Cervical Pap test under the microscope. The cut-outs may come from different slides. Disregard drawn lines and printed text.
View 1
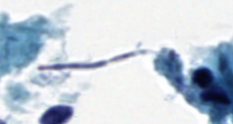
Candida spp.
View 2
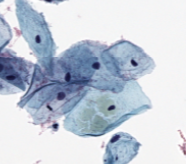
This shows intermediate squamous cell(s).
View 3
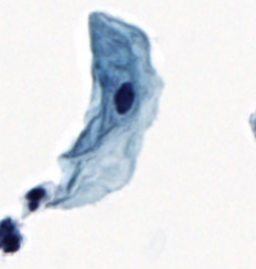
Intermediate squamous cell(s). Category: normal cellular component.
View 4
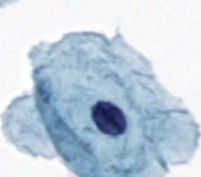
Read as intermediate squamous cell(s).
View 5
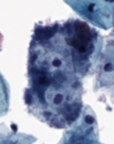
Gardnerella vaginalis (shift in flora suggestive of bacterial vaginosis).
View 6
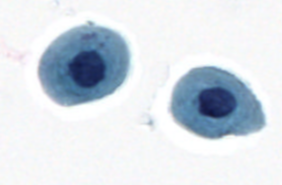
Parabasal cell(s). Category: normal cellular component.
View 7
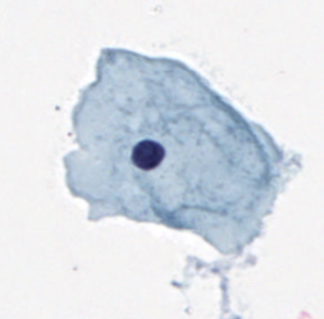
Intermediate squamous cell(s).
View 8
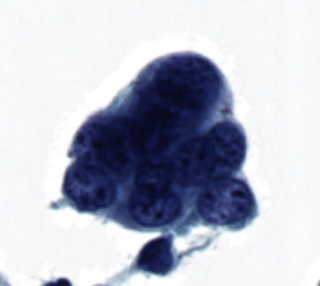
Read as high-grade squamous intraepithelial lesion (HSIL).